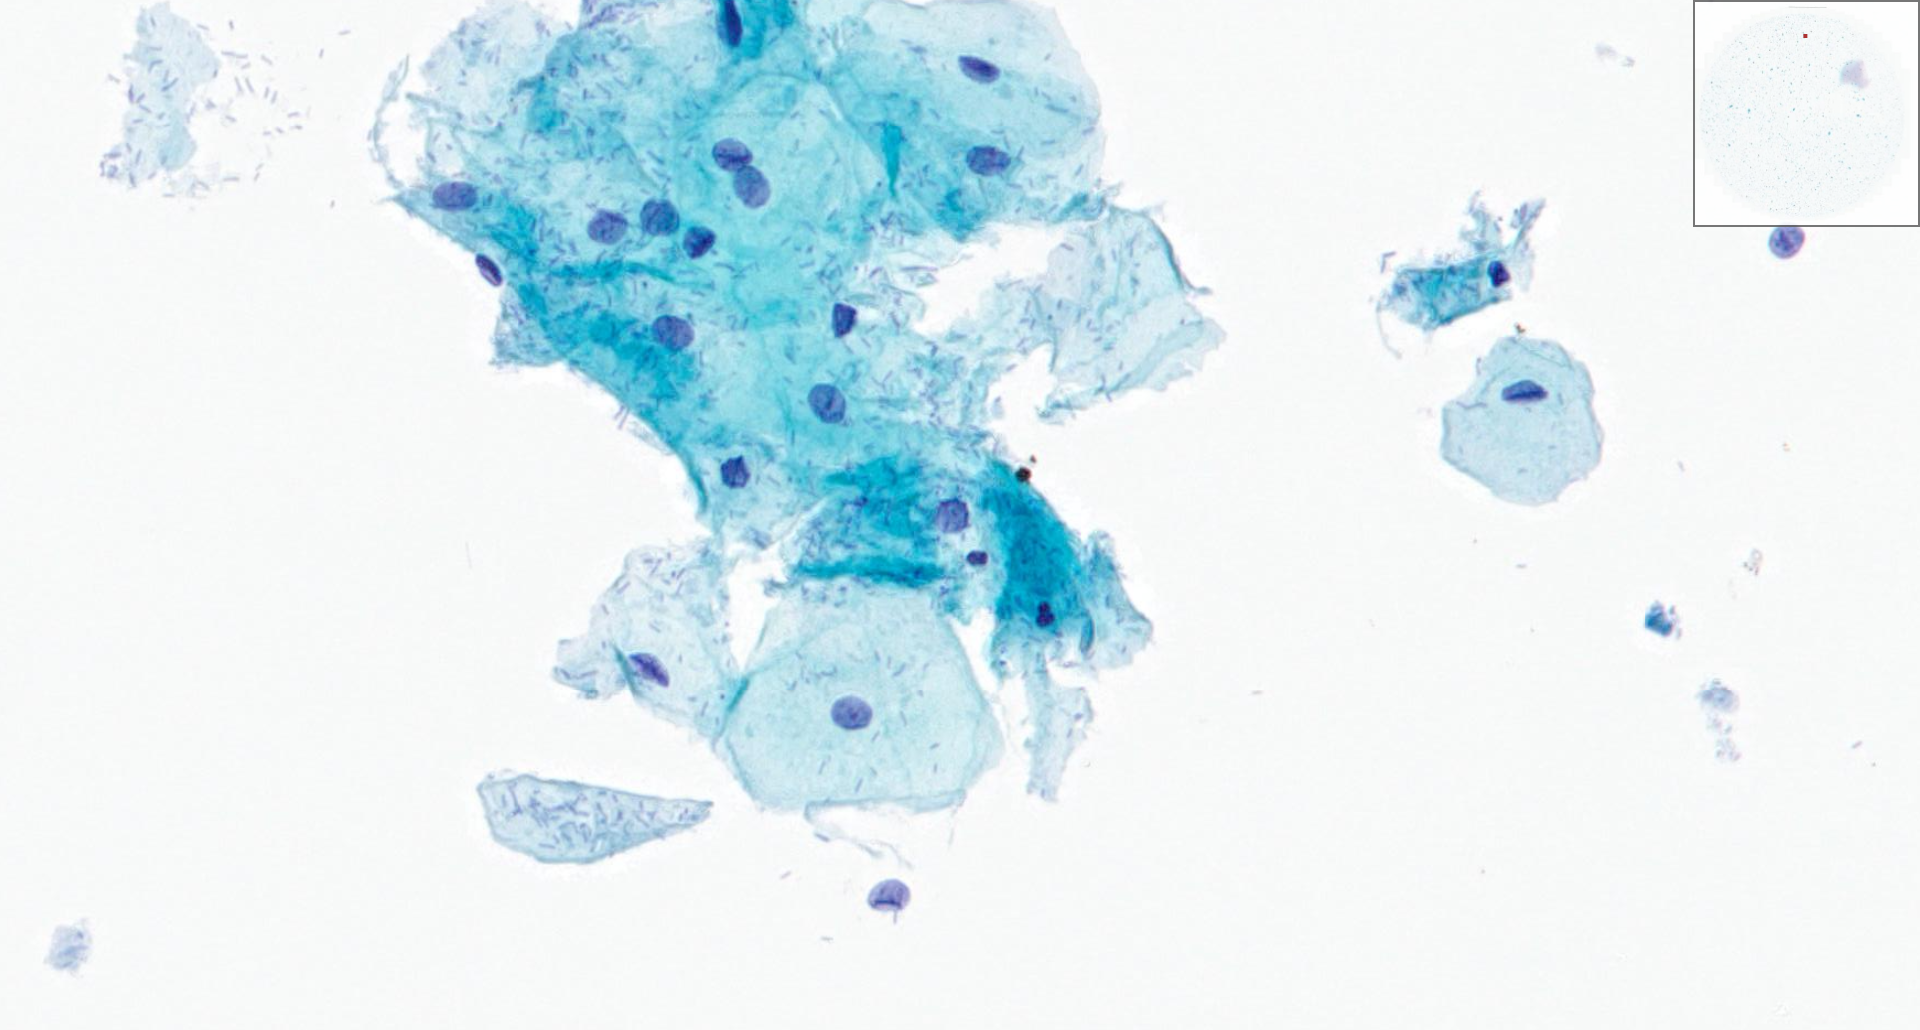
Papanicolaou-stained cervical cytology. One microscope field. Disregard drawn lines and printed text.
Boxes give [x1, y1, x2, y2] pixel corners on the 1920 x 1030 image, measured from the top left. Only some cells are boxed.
Intermediate squamous cell(s) at [711, 558, 1048, 861]
Lymphocyte(s) at [837, 858, 949, 942]
Intermediate squamous cell(s) at [1431, 328, 1619, 524]